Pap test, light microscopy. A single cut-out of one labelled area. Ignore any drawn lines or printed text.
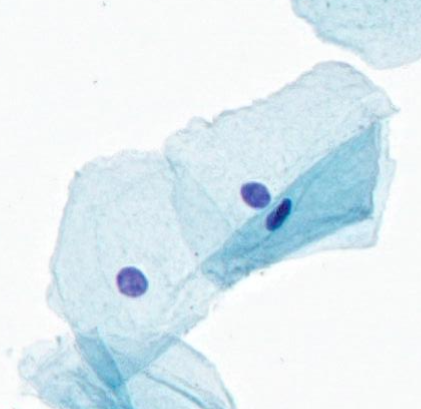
This shows intermediate squamous cell(s).